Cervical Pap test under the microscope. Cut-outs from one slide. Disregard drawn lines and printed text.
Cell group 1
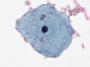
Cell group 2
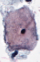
Cell group 1: intermediate squamous cell(s)
Cell group 2: superficial squamous cell(s)